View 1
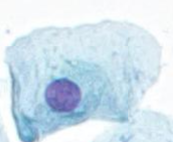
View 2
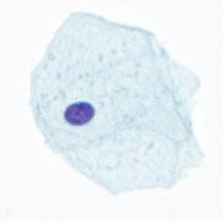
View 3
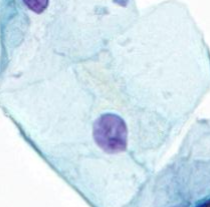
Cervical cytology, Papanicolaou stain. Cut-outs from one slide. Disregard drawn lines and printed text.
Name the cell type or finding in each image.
View 1: intermediate squamous cell(s)
View 2: superficial squamous cell(s)
View 3: intermediate squamous cell(s)